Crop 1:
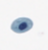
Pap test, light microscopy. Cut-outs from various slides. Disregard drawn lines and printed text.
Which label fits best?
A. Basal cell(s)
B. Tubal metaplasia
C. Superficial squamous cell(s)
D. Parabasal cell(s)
D. Parabasal cell(s)
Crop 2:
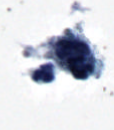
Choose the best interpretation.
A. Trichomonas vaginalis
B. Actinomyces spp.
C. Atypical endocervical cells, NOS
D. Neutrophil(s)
D. Neutrophil(s)
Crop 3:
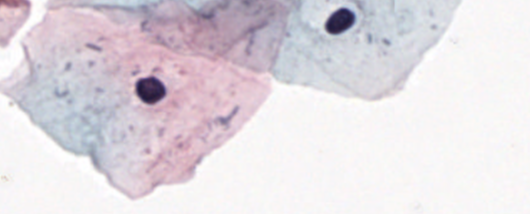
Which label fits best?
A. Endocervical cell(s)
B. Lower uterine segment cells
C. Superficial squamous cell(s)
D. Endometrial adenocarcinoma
C. Superficial squamous cell(s)